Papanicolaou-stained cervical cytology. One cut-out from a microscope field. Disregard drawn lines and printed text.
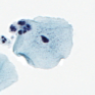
{"finding": "intermediate squamous cell(s)", "category": "normal cellular component"}